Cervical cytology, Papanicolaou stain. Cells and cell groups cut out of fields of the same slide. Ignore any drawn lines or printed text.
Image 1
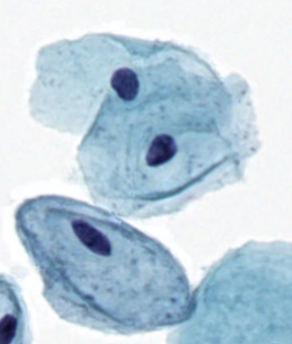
This shows intermediate squamous cell(s).
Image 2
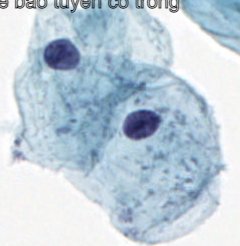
Seen here: intermediate squamous cell(s) (category: normal cellular component).
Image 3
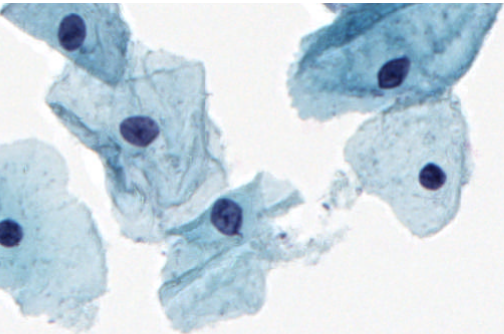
Intermediate squamous cell(s).
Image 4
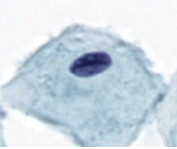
Seen here: intermediate squamous cell(s) (category: normal cellular component).
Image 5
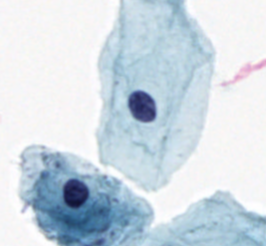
Read as intermediate squamous cell(s).
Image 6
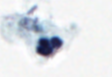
Read as polymorphonuclear neutrophil(s).